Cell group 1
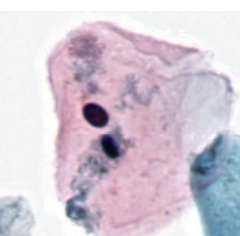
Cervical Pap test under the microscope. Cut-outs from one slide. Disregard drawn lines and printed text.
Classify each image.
This shows superficial squamous cell(s).
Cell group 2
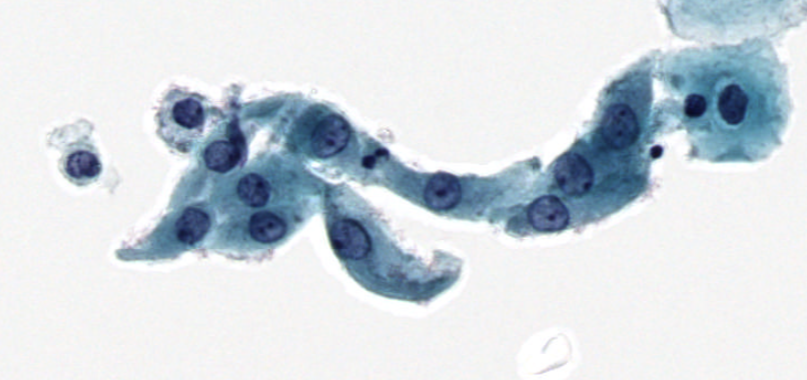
Squamous metaplasia.
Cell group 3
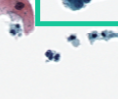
The finding here is neutrophil(s).
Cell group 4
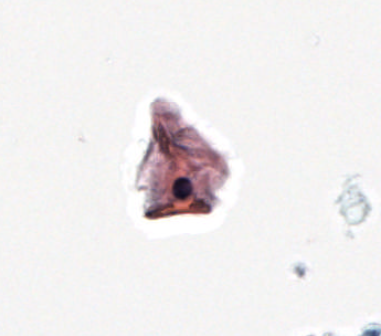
The finding here is superficial squamous cell(s).
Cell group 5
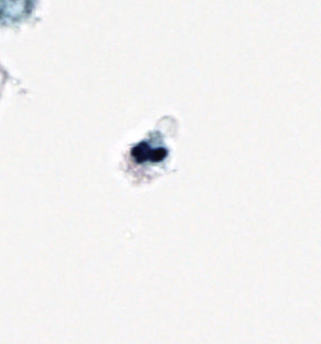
This shows neutrophil(s).
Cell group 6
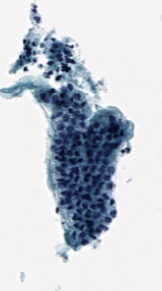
The finding here is endocervical cells with repair.